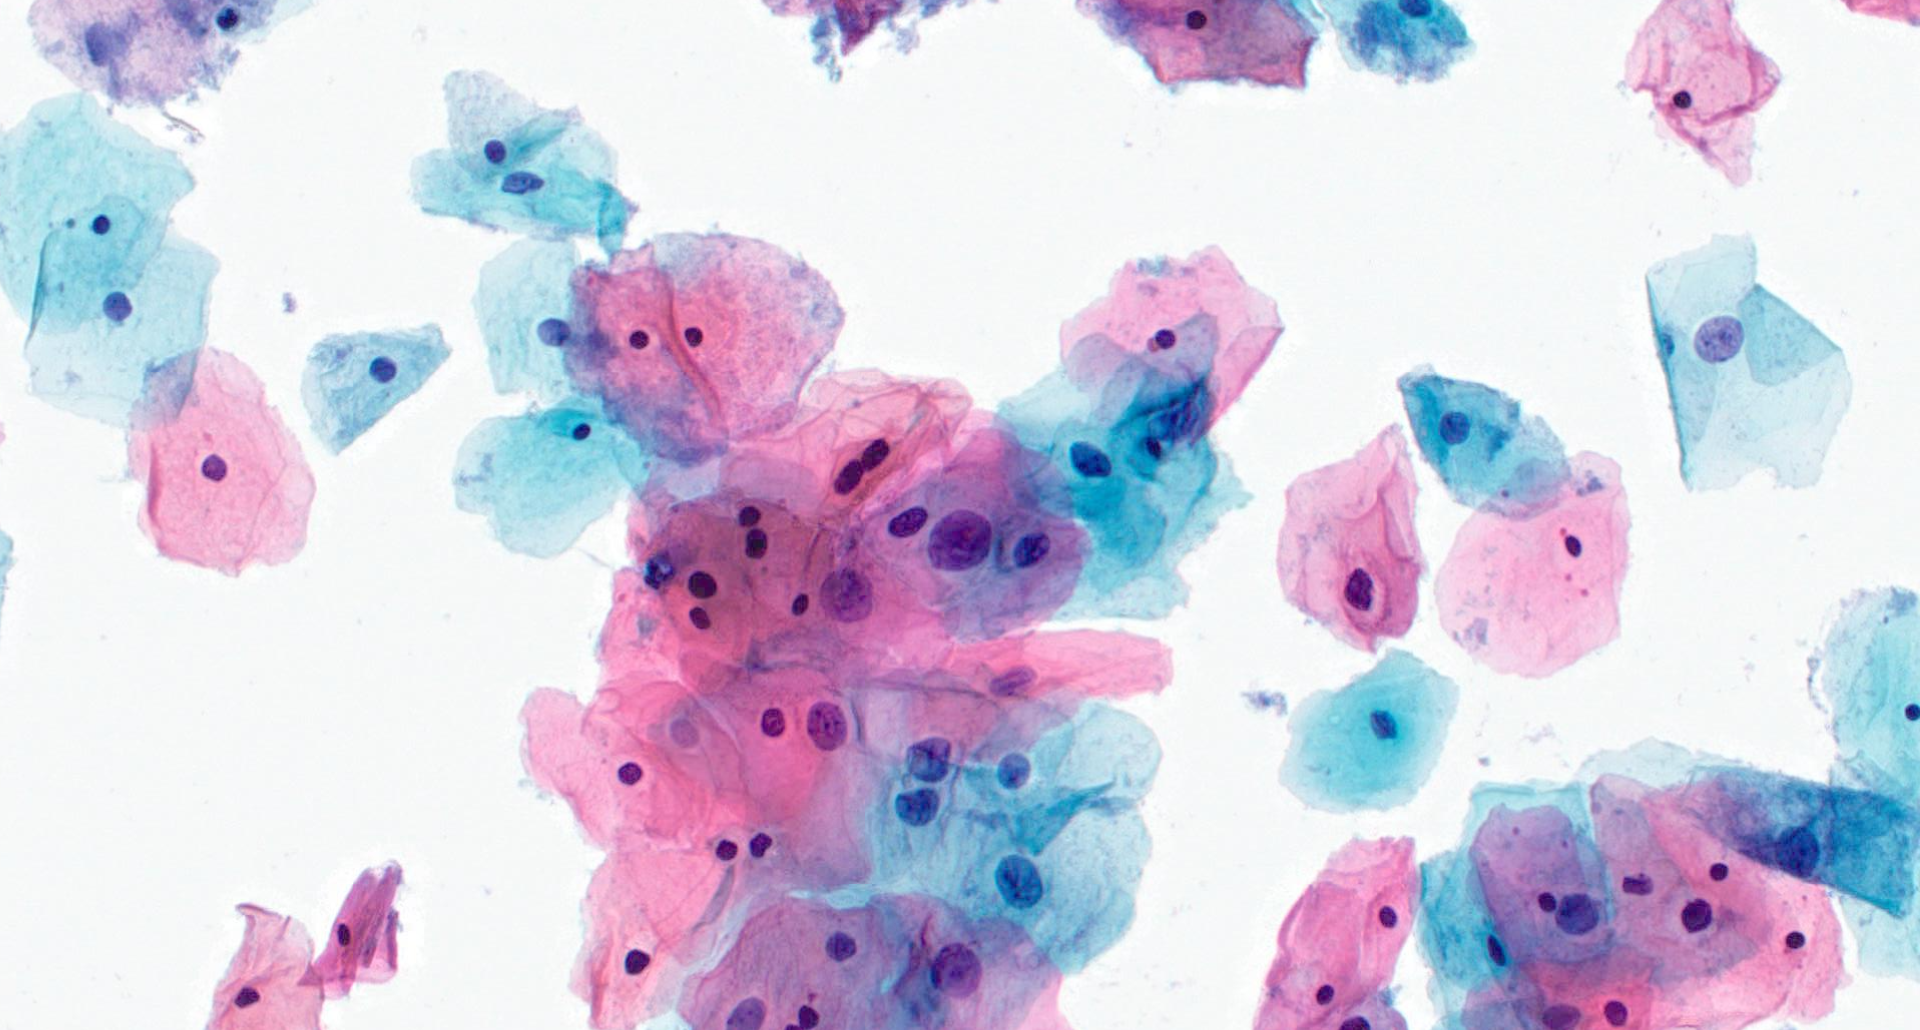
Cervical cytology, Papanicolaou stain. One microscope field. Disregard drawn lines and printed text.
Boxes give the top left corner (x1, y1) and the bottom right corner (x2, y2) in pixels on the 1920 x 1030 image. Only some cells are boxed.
- x1=704, y1=369, x2=1119, y2=683: ASC-US
- x1=1272, y1=661, x2=1471, y2=818: intermediate squamous cell(s)
- x1=1629, y1=216, x2=1895, y2=521: intermediate squamous cell(s)